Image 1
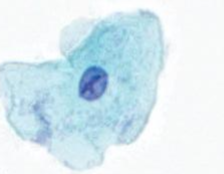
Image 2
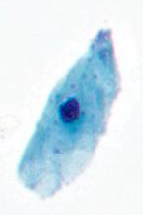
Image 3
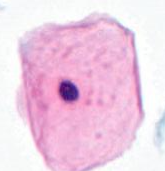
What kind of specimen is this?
Cervical Pap test under the microscope.
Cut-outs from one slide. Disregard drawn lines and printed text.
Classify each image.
Image 1: intermediate squamous cell(s)
Image 2: superficial squamous cell(s)
Image 3: superficial squamous cell(s)